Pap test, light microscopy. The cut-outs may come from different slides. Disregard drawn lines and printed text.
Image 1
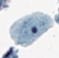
Interpretation: superficial squamous cell(s).
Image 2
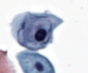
This shows low-grade squamous intraepithelial lesion (LSIL).
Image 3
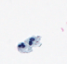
Polymorphonuclear neutrophil(s).
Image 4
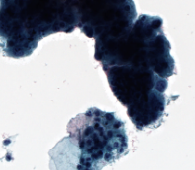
Read as HSIL.
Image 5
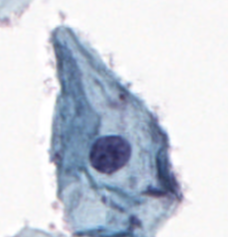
Seen here: intermediate squamous cell(s) (category: normal cellular component).
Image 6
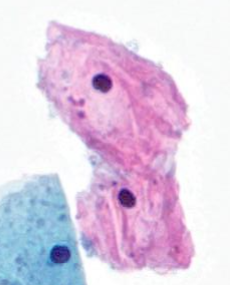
This shows superficial squamous cell(s).